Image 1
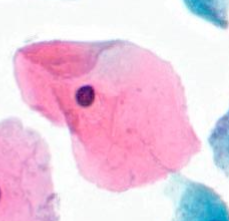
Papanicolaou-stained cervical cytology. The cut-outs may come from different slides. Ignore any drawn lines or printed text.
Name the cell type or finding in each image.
Interpretation: superficial squamous cell(s).
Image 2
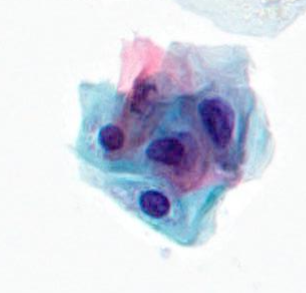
This shows atypical squamous cells of undetermined significance (ASC-US).
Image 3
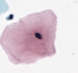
Read as superficial squamous cell(s).
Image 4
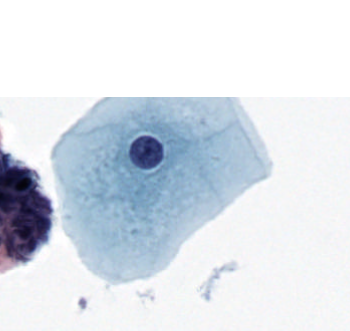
The finding here is superficial squamous cell(s).
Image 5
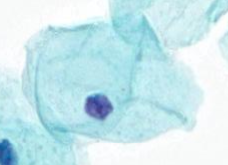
This shows intermediate squamous cell(s).